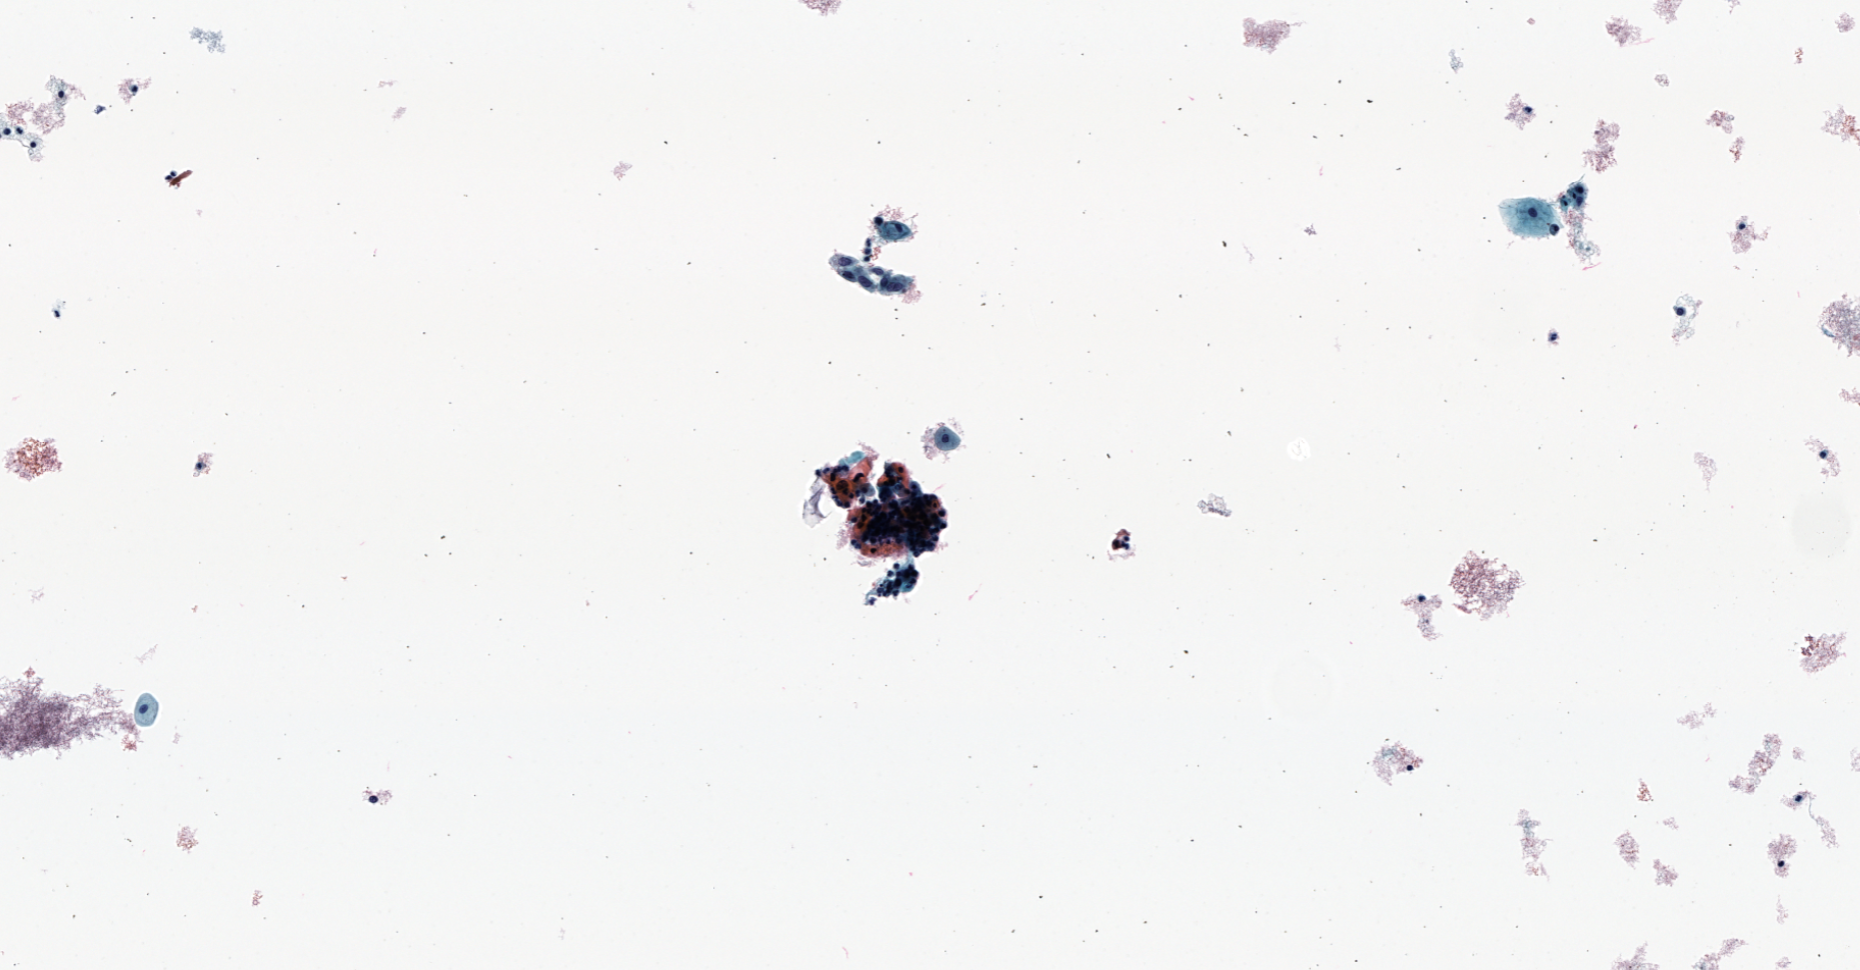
Pap test, light microscopy.
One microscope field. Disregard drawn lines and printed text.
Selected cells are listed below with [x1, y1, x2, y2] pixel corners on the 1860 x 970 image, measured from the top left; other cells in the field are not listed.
Parabasal cell(s) at [110, 685, 201, 736]
HSIL at [807, 250, 916, 310]
Squamous metaplasia at [927, 414, 970, 460]
Squamous metaplasia at [1661, 290, 1709, 350]